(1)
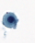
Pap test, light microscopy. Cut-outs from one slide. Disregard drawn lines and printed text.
{"finding": "parabasal cell(s)", "category": "normal cellular component"}
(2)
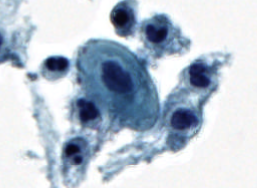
{"finding": "parabasal cell(s)", "category": "normal cellular component"}
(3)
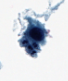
{"finding": "HSIL", "category": "epithelial cell abnormality, squamous"}
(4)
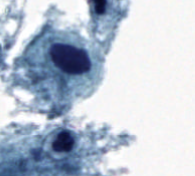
{"finding": "parabasal cell(s)", "category": "normal cellular component"}
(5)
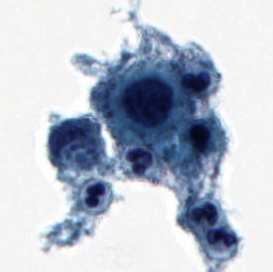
{"finding": "parabasal cell(s)", "category": "normal cellular component"}